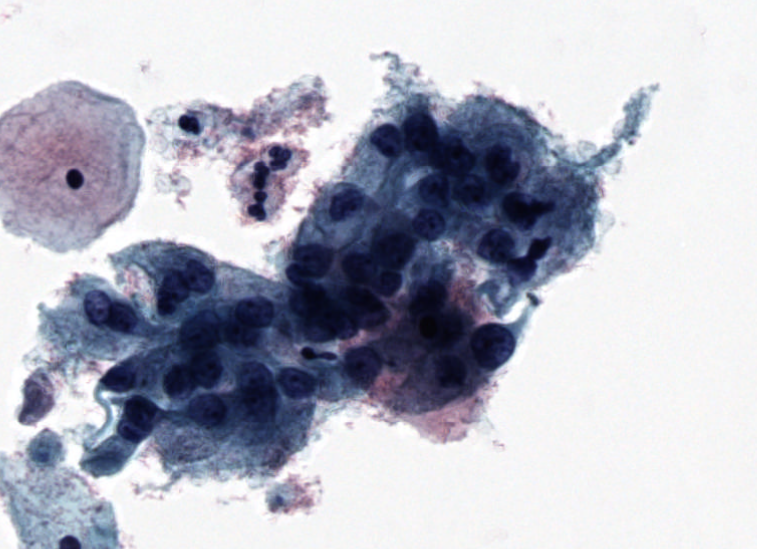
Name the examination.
Cervical cytology, Papanicolaou stain.
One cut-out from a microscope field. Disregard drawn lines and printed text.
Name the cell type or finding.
Seen here: endocervical glandular cell(s) (category: normal cellular component).